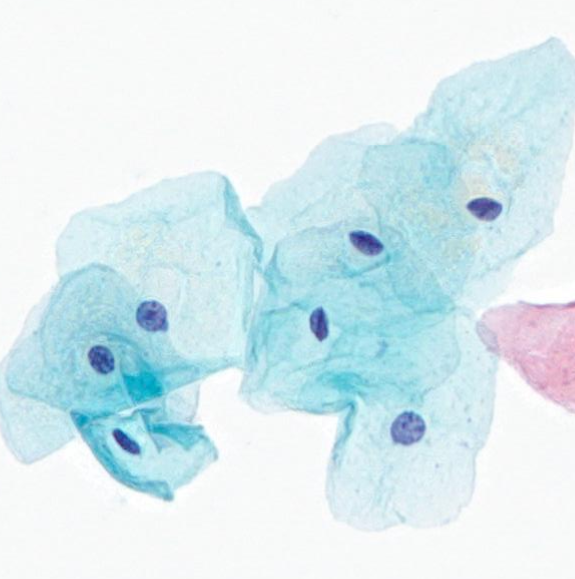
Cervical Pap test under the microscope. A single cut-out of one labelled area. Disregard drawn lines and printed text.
Finding: intermediate squamous cell(s)
Category: normal cellular component